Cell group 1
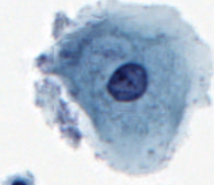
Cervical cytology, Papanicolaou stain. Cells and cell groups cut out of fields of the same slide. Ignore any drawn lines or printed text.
This shows intermediate squamous cell(s).
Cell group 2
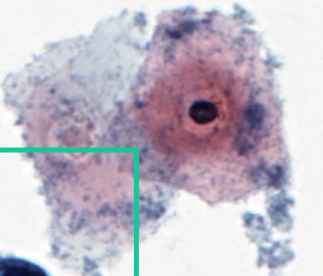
Read as Gardnerella vaginalis (shift in flora suggestive of bacterial vaginosis).
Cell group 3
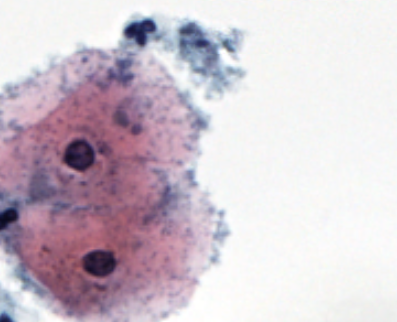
This shows Gardnerella vaginalis (shift in flora suggestive of bacterial vaginosis).
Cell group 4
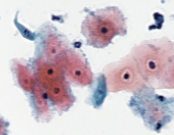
This shows Gardnerella vaginalis (shift in flora suggestive of bacterial vaginosis).
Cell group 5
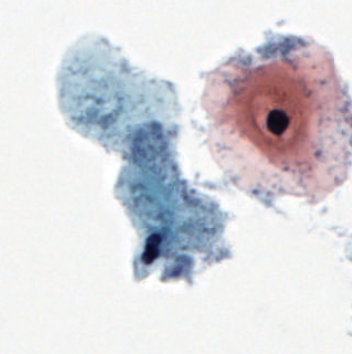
Read as Gardnerella vaginalis (shift in flora suggestive of bacterial vaginosis).